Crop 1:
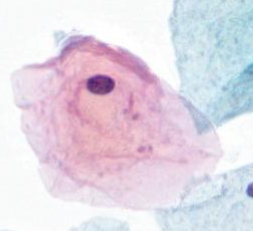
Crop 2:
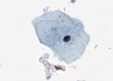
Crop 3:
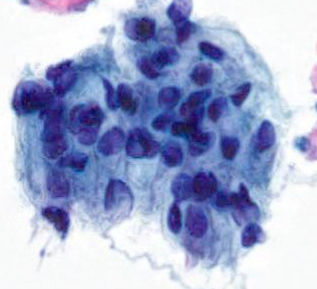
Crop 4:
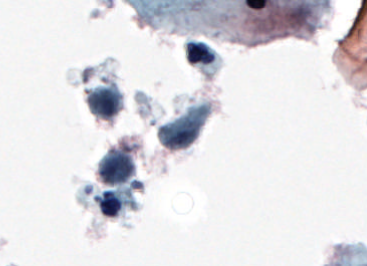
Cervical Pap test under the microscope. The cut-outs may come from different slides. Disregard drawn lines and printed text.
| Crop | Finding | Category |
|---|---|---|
| 1 | superficial squamous cell(s) | normal cellular component |
| 2 | intermediate squamous cell(s) | normal cellular component |
| 3 | endocervical glandular cell(s) | normal cellular component |
| 4 | Trichomonas vaginalis | organism |